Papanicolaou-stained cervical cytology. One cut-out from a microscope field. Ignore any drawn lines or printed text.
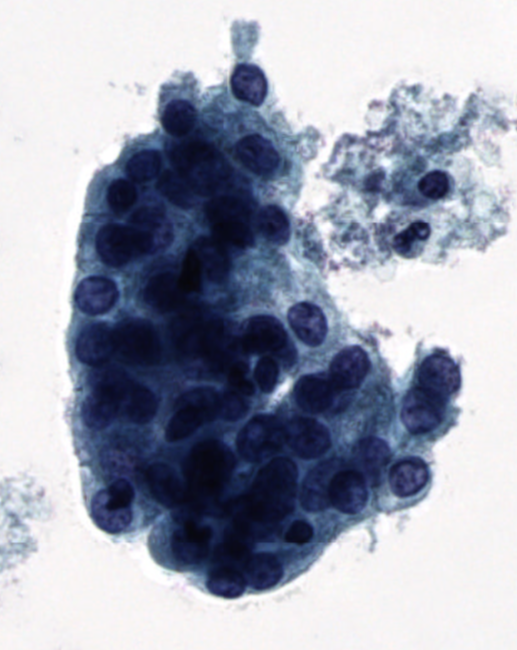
Finding: endocervical glandular cell(s)
Category: normal cellular component